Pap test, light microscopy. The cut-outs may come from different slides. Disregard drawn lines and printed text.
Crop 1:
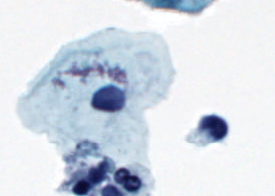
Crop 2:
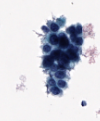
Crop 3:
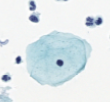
Crop 1: intermediate squamous cell(s)
Crop 2: squamous cell carcinoma
Crop 3: intermediate squamous cell(s)